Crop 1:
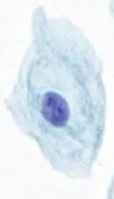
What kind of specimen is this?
Papanicolaou-stained cervical cytology.
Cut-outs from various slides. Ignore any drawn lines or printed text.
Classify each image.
Intermediate squamous cell(s). Category: normal cellular component.
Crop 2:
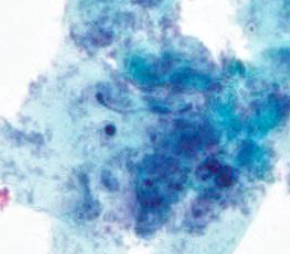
This shows Gardnerella vaginalis (shift in flora suggestive of bacterial vaginosis).
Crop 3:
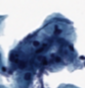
Gardnerella vaginalis (shift in flora suggestive of bacterial vaginosis). Category: organism.
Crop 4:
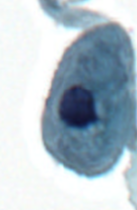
Read as parabasal cell(s).
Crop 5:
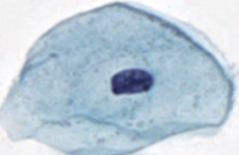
Seen here: intermediate squamous cell(s) (category: normal cellular component).